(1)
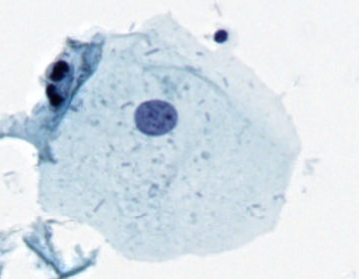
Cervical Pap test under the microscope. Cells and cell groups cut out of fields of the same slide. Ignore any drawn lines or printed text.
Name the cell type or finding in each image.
Read as intermediate squamous cell(s).
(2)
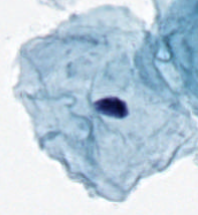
Read as superficial squamous cell(s).
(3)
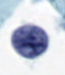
Read as lymphocyte(s).